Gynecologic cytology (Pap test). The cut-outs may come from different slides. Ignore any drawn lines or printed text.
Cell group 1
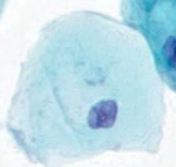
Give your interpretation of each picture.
Intermediate squamous cell(s).
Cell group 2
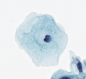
The finding here is intermediate squamous cell(s).
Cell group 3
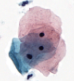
This shows superficial squamous cell(s).
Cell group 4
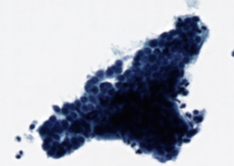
Read as endocervical cell(s).